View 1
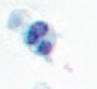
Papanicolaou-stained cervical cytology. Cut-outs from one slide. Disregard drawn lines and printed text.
The finding here is neutrophil(s).
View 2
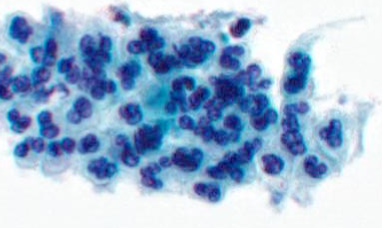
This shows neutrophil(s).
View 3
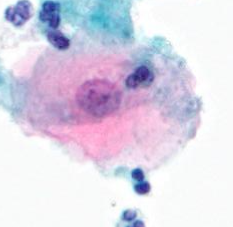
Read as intermediate squamous cell(s).
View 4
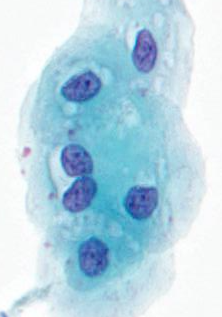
The finding here is intermediate squamous cell(s).
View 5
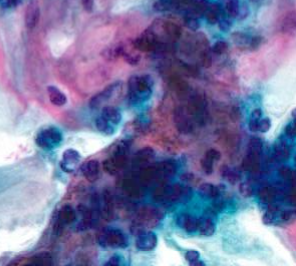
Read as neutrophil(s).